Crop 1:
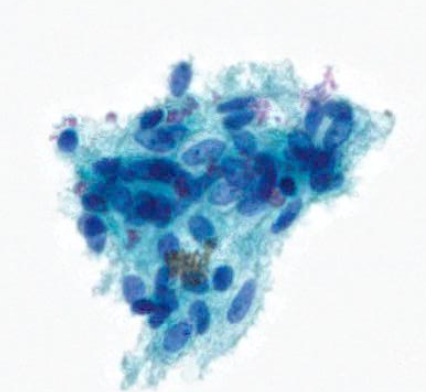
Pap test, light microscopy.
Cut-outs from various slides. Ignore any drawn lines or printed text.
Interpretation: squamous metaplasia.
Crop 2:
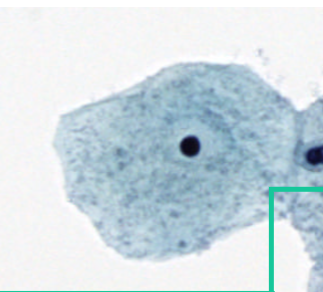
Seen here: superficial squamous cell(s) (category: normal cellular component).
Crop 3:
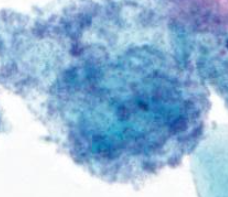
Read as Gardnerella vaginalis (shift in flora suggestive of bacterial vaginosis).
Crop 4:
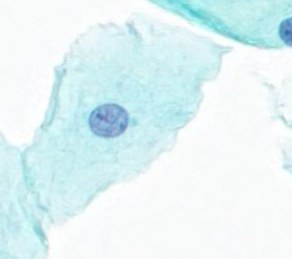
Read as intermediate squamous cell(s).
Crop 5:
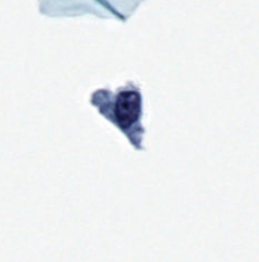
The finding here is histiocyte(s).